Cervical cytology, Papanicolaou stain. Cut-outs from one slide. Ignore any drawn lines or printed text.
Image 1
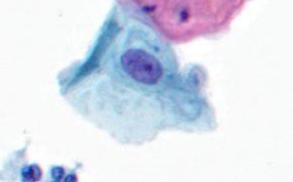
Interpretation: intermediate squamous cell(s).
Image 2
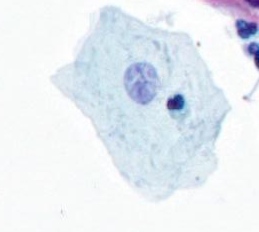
Seen here: intermediate squamous cell(s) (category: normal cellular component).